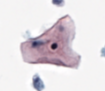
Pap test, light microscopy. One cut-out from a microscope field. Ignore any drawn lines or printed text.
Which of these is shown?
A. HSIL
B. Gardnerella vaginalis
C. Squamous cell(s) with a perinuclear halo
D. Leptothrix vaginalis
C. Squamous cell(s) with a perinuclear halo